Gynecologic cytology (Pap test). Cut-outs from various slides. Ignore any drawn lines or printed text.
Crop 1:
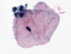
Superficial squamous cell(s).
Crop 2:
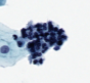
Interpretation: polymorphonuclear neutrophil(s).
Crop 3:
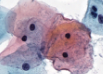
Superficial squamous cell(s).
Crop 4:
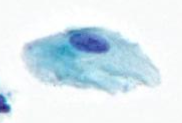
ASC-US.
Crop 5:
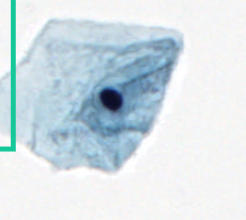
Seen here: intermediate squamous cell(s) (category: normal cellular component).